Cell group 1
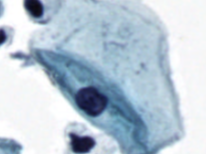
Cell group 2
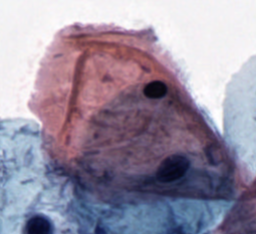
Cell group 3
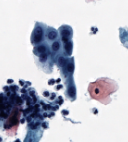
Pap test, light microscopy.
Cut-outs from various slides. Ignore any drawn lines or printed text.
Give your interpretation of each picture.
Cell group 1: superficial squamous cell(s)
Cell group 2: superficial squamous cell(s)
Cell group 3: parabasal cell(s)